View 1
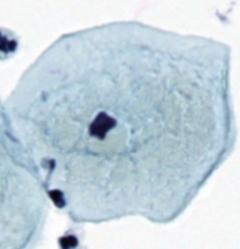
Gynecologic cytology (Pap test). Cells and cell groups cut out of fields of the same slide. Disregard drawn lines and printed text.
Finding: superficial squamous cell(s)
Category: normal cellular component
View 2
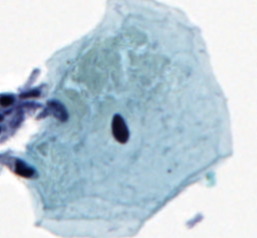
Finding: superficial squamous cell(s)
Category: normal cellular component
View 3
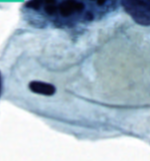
Finding: superficial squamous cell(s)
Category: normal cellular component